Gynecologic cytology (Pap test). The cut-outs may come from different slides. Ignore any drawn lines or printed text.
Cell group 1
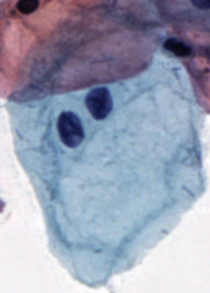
The finding here is intermediate squamous cell(s).
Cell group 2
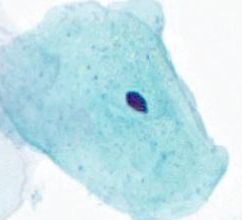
Seen here: superficial squamous cell(s) (category: normal cellular component).
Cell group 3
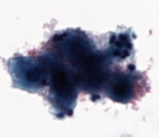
Cellular changes consistent with herpes simplex virus. Category: organism.
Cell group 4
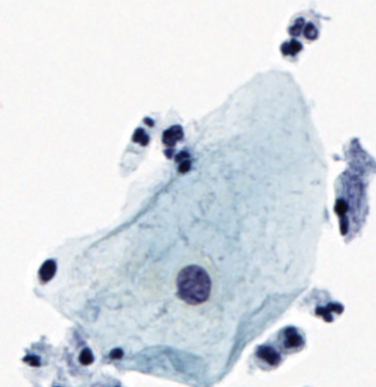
This shows intermediate squamous cell(s).